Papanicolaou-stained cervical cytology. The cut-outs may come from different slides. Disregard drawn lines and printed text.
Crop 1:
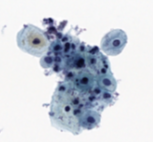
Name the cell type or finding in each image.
ASC-H. Category: epithelial cell abnormality, squamous.
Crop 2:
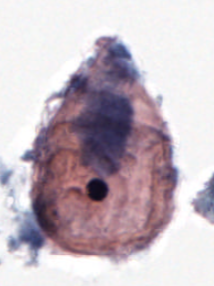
This shows superficial squamous cell(s).
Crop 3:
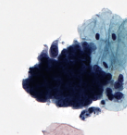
Read as adenocarcinoma, not otherwise specified.
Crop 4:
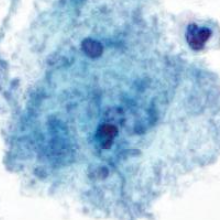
Shift in flora suggestive of bacterial vaginosis.